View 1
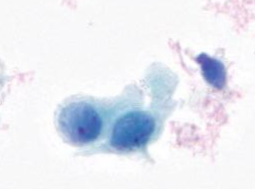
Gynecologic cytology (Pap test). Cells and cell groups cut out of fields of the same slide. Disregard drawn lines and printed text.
Read as high-grade squamous intraepithelial lesion (HSIL).
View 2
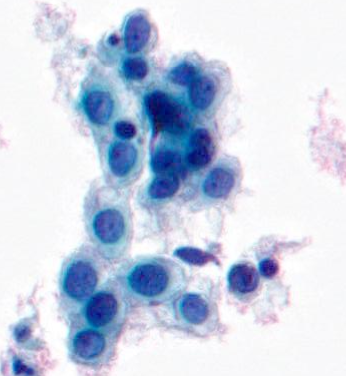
This shows high-grade squamous intraepithelial lesion (HSIL).